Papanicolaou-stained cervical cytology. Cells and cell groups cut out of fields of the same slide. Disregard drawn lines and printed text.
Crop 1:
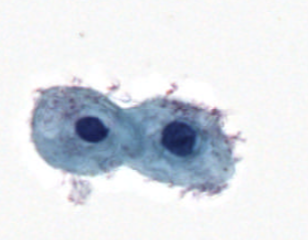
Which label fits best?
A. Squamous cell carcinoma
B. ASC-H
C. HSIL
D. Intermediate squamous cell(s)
D. Intermediate squamous cell(s)
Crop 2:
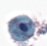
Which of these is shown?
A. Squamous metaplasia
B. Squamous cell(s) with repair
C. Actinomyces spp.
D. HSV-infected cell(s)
A. Squamous metaplasia